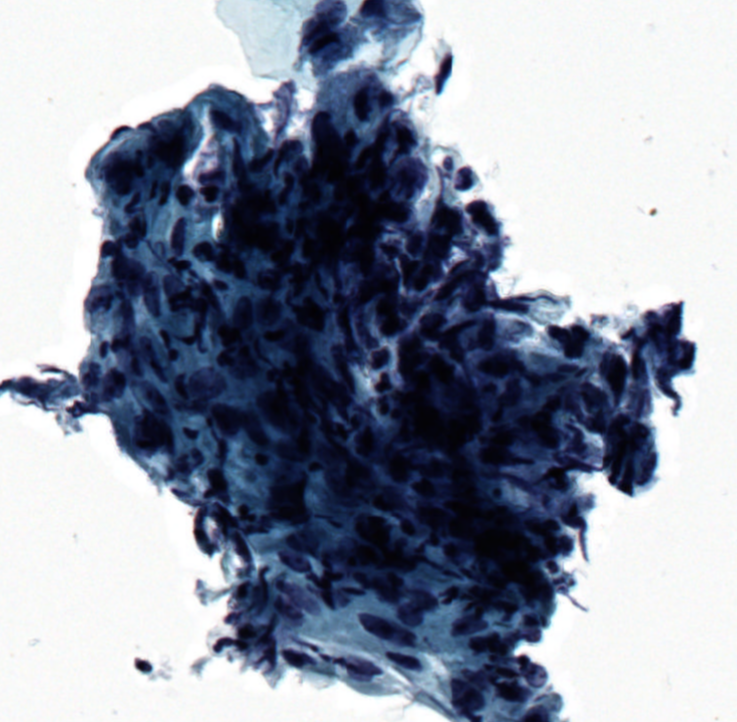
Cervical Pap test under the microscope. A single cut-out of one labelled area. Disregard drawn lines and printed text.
This shows parabasal cell(s).